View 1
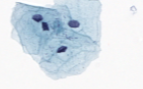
Cervical Pap test under the microscope.
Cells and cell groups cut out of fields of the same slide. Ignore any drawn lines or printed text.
Interpretation: intermediate squamous cell(s).
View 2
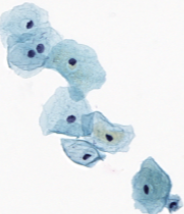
Seen here: intermediate squamous cell(s) (category: normal cellular component).
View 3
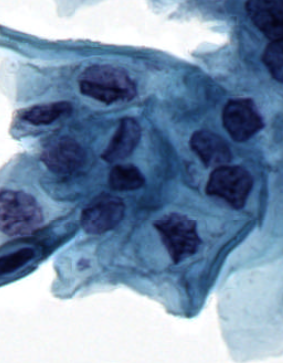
LSIL.